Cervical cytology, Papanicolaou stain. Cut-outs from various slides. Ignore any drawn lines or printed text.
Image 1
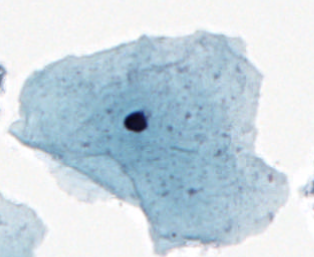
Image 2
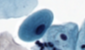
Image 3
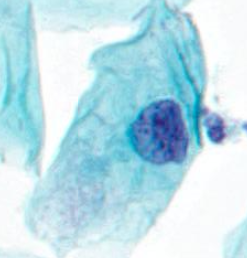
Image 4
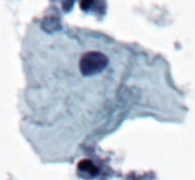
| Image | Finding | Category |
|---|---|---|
| 1 | superficial squamous cell(s) | normal cellular component |
| 2 | squamous metaplasia | non-neoplastic finding |
| 3 | LSIL | epithelial cell abnormality, squamous |
| 4 | intermediate squamous cell(s) | normal cellular component |